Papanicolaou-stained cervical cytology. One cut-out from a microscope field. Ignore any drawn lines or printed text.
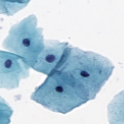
{"finding": "intermediate squamous cell(s)", "category": "normal cellular component"}